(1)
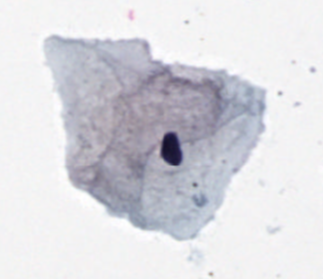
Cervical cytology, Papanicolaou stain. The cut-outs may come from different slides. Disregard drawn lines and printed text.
Superficial squamous cell(s).
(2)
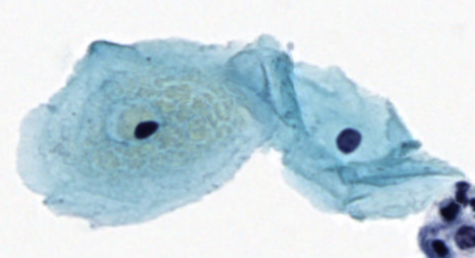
Superficial squamous cell(s).
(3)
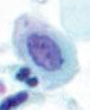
Interpretation: squamous metaplasia.
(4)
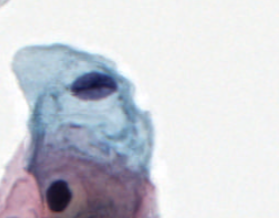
Intermediate squamous cell(s). Category: normal cellular component.